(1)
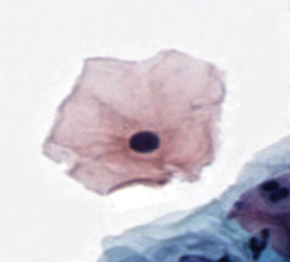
Papanicolaou-stained cervical cytology.
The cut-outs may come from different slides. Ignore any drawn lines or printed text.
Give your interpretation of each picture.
Superficial squamous cell(s). Category: normal cellular component.
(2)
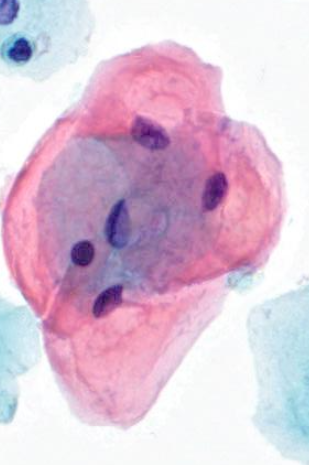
Superficial squamous cell(s). Category: normal cellular component.
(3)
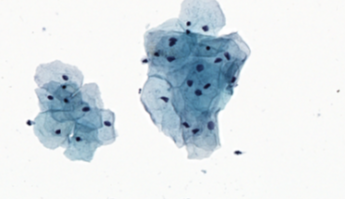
This shows superficial squamous cell(s).
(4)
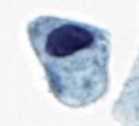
Read as ASC-H.